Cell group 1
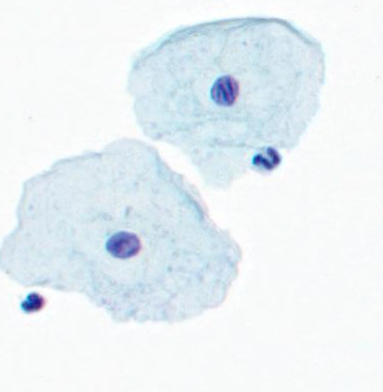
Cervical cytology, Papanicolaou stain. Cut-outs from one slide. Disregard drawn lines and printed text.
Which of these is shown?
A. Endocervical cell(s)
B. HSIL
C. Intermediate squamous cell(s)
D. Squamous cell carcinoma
C. Intermediate squamous cell(s)
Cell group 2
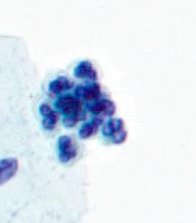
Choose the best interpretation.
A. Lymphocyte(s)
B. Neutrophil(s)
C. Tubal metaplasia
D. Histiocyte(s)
B. Neutrophil(s)
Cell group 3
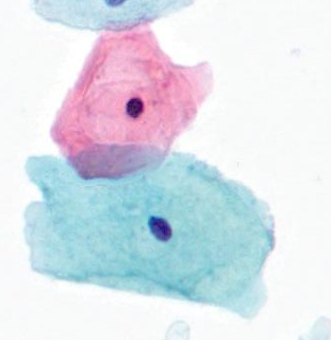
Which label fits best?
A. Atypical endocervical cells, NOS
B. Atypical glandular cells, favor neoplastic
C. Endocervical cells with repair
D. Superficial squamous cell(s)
D. Superficial squamous cell(s)